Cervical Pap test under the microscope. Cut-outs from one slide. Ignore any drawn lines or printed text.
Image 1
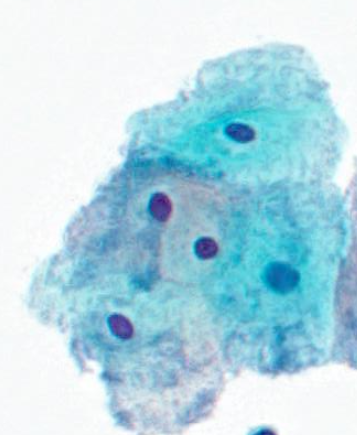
{"finding": "Gardnerella vaginalis", "category": "organism"}
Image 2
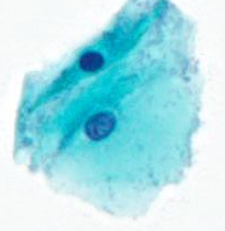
{"finding": "intermediate squamous cell(s)", "category": "normal cellular component"}
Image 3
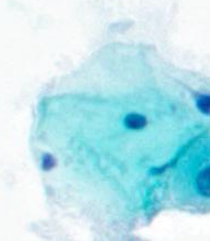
{"finding": "superficial squamous cell(s)", "category": "normal cellular component"}
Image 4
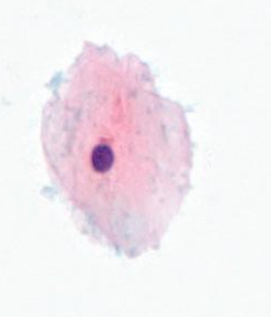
{"finding": "superficial squamous cell(s)", "category": "normal cellular component"}
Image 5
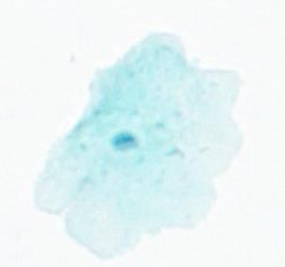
{"finding": "superficial squamous cell(s)", "category": "normal cellular component"}
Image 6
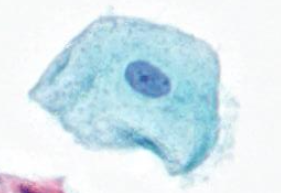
{"finding": "intermediate squamous cell(s)", "category": "normal cellular component"}